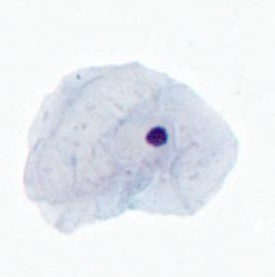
Gynecologic cytology (Pap test).
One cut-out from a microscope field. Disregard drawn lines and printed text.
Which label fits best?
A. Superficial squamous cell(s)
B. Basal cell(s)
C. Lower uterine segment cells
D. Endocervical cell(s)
A. Superficial squamous cell(s)